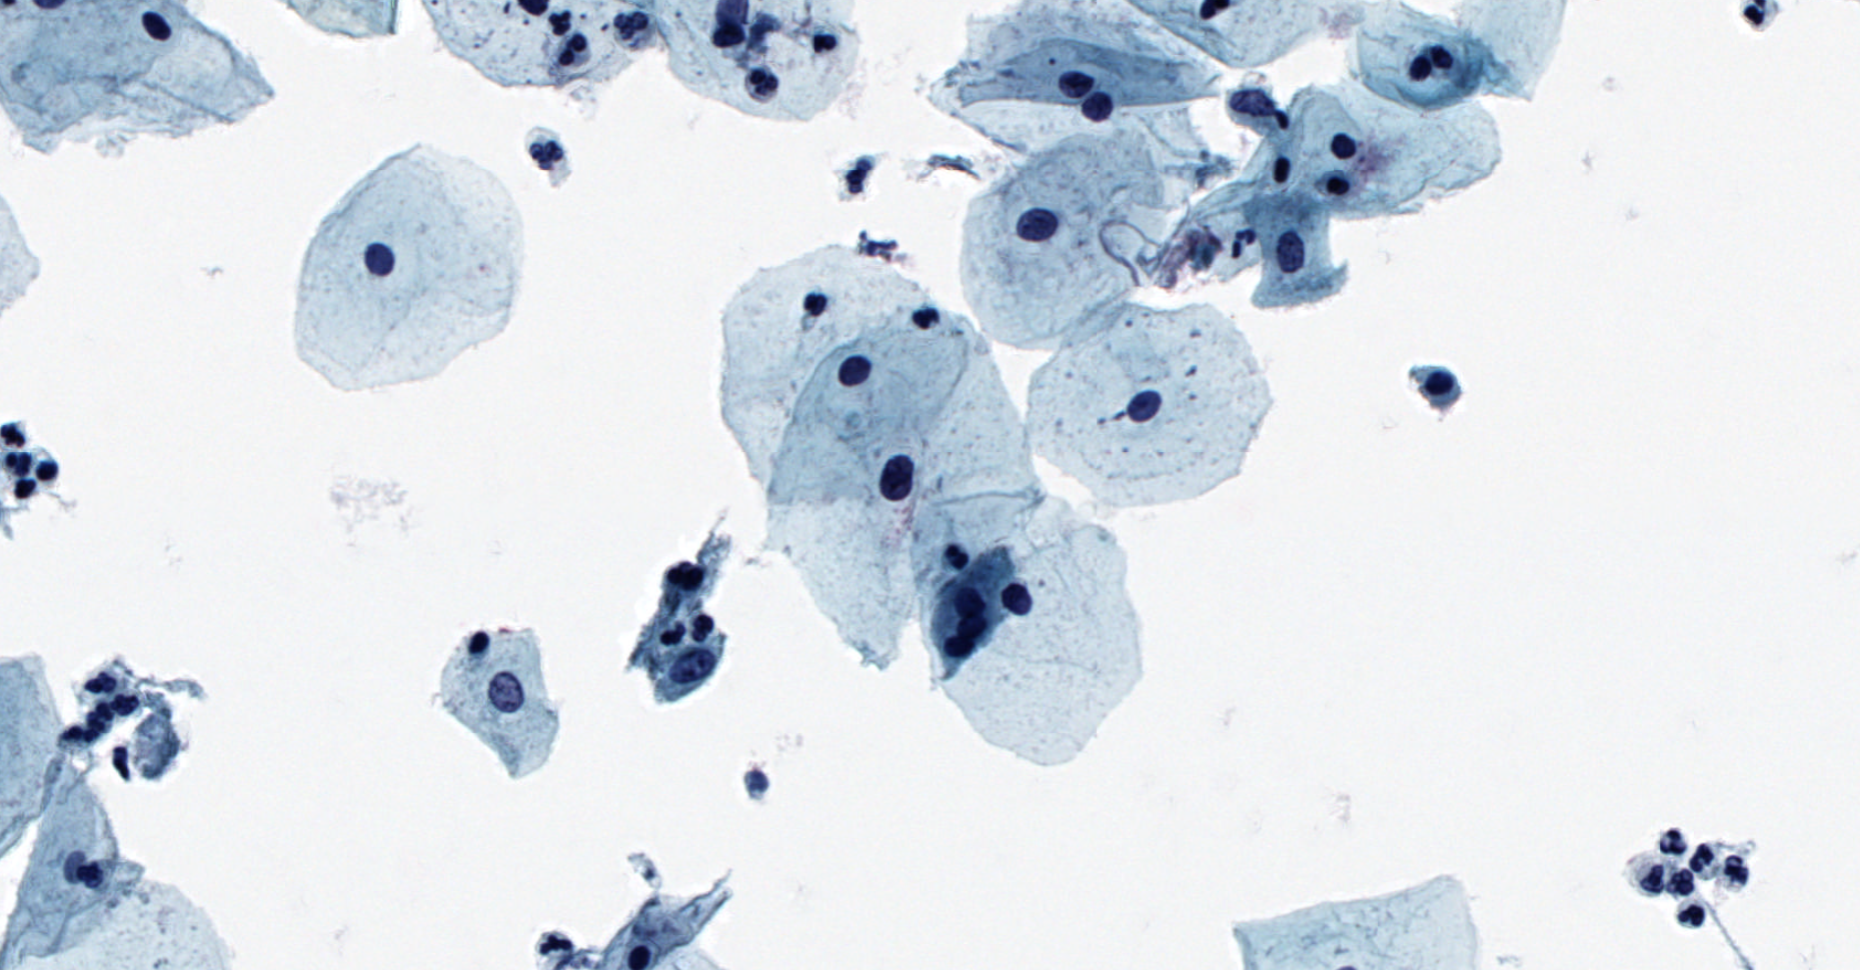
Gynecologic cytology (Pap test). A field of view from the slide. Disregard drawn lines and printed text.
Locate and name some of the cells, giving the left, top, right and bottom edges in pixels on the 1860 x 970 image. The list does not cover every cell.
Polymorphonuclear neutrophil(s) at left=4, top=414, right=103, bottom=534
Superficial squamous cell(s) at left=6, top=5, right=336, bottom=152
Intermediate squamous cell(s) at left=253, top=152, right=535, bottom=416
Intermediate squamous cell(s) at left=389, top=608, right=616, bottom=836
Intermediate squamous cell(s) at left=671, top=14, right=1574, bottom=720
Polymorphonuclear neutrophil(s) at left=1604, top=810, right=1803, bottom=949